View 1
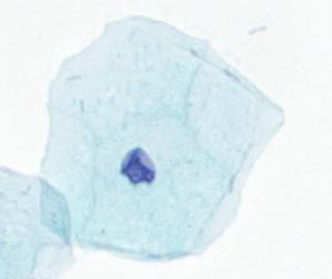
Gynecologic cytology (Pap test).
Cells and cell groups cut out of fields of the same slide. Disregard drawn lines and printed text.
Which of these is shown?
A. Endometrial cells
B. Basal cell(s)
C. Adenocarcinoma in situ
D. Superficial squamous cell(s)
D. Superficial squamous cell(s)
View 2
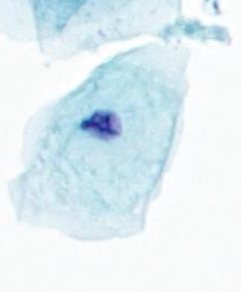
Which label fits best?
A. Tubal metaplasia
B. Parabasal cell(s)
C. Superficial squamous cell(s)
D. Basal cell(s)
C. Superficial squamous cell(s)